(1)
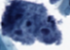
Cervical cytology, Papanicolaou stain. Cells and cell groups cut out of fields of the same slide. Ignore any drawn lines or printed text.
Interpretation: Gardnerella vaginalis (shift in flora suggestive of bacterial vaginosis).
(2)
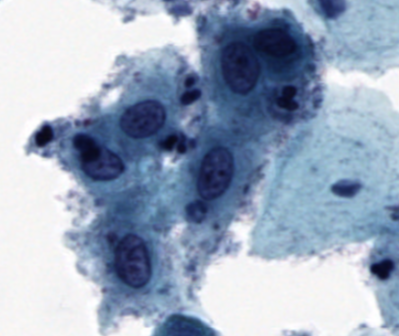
Endocervical glandular cell(s). Category: normal cellular component.
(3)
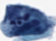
Read as Gardnerella vaginalis (shift in flora suggestive of bacterial vaginosis).
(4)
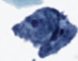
This shows Gardnerella vaginalis (shift in flora suggestive of bacterial vaginosis).
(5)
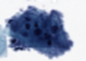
Interpretation: Gardnerella vaginalis (shift in flora suggestive of bacterial vaginosis).
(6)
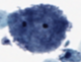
Interpretation: Gardnerella vaginalis (shift in flora suggestive of bacterial vaginosis).
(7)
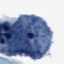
This shows Gardnerella vaginalis (shift in flora suggestive of bacterial vaginosis).
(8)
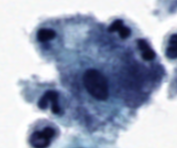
Seen here: Gardnerella vaginalis (shift in flora suggestive of bacterial vaginosis) (category: organism).